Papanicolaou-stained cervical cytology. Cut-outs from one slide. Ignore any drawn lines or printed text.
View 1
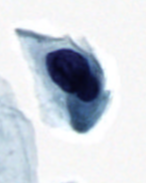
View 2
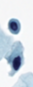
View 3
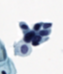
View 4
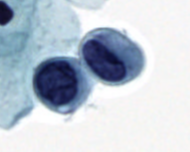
View 1: high-grade squamous intraepithelial lesion (HSIL)
View 2: high-grade squamous intraepithelial lesion (HSIL)
View 3: parabasal cell(s)
View 4: high-grade squamous intraepithelial lesion (HSIL)